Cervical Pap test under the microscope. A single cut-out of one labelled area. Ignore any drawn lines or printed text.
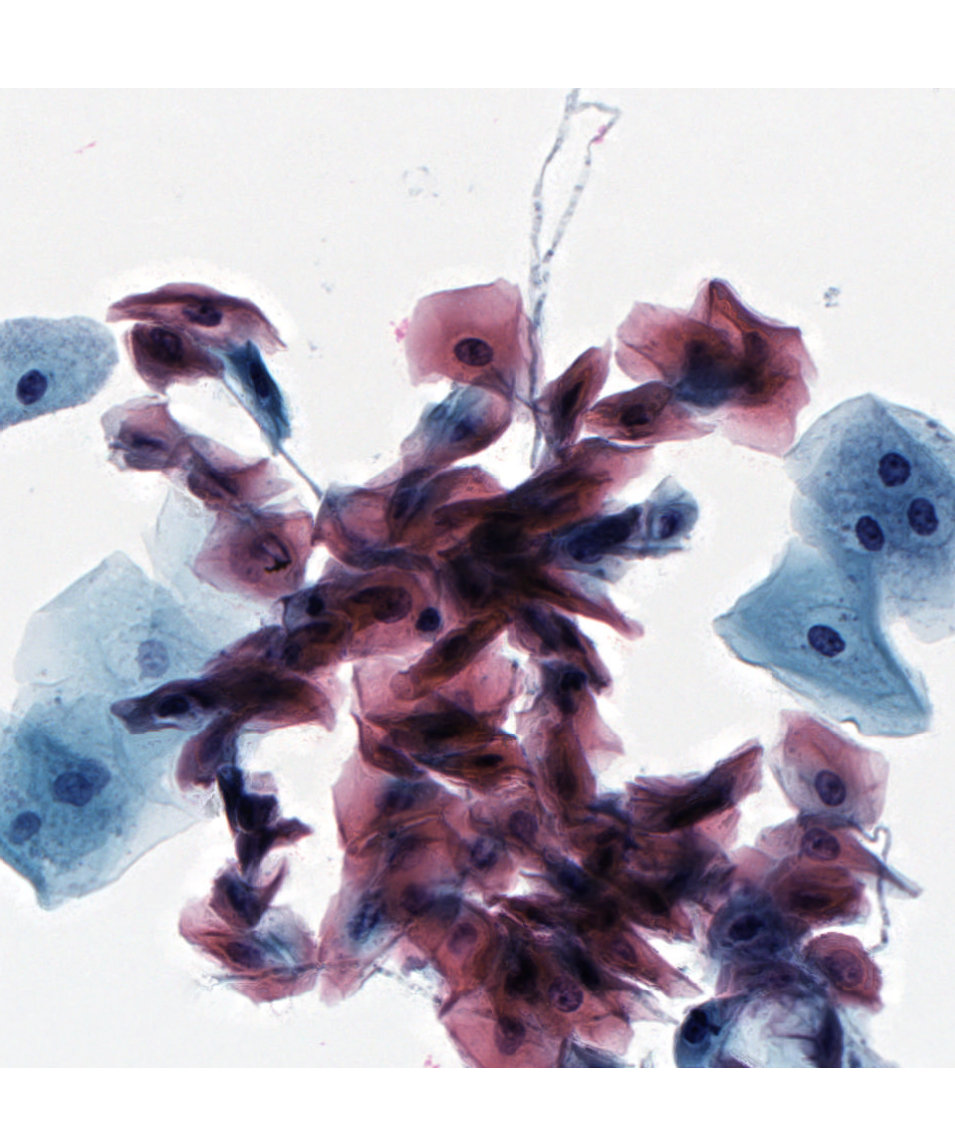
Finding: fungal organisms morphologically consistent with Candida spp.
Category: organism